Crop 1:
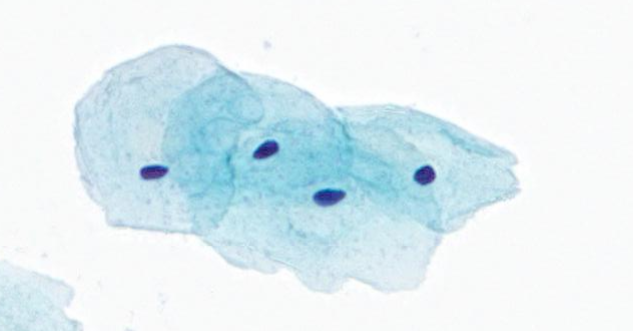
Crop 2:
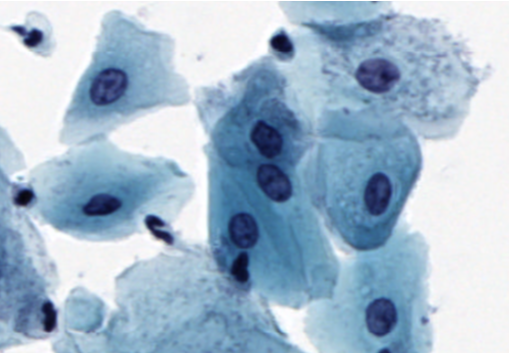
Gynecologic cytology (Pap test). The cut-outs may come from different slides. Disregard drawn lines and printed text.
Crop 1: superficial squamous cell(s)
Crop 2: intermediate squamous cell(s)